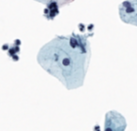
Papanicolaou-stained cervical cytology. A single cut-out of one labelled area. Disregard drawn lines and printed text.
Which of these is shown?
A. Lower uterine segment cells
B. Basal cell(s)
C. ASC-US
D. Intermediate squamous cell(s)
D. Intermediate squamous cell(s)